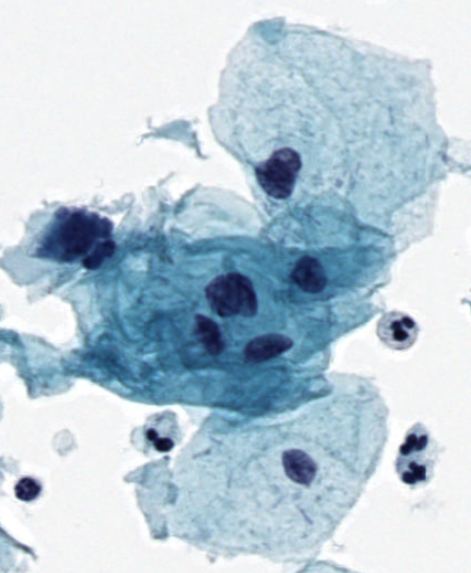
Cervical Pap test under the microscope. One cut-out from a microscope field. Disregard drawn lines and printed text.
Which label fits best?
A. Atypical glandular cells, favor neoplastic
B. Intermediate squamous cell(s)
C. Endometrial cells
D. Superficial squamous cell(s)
B. Intermediate squamous cell(s)